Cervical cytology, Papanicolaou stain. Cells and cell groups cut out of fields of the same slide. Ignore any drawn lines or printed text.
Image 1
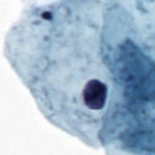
Finding: intermediate squamous cell(s)
Category: normal cellular component
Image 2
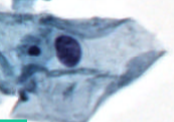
Finding: intermediate squamous cell(s)
Category: normal cellular component
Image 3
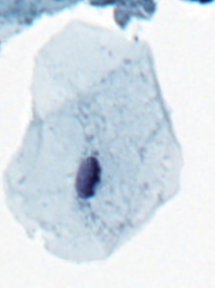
Finding: superficial squamous cell(s)
Category: normal cellular component
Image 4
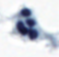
Finding: neutrophil(s)
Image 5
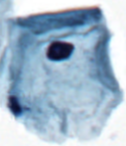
Finding: superficial squamous cell(s)
Category: normal cellular component
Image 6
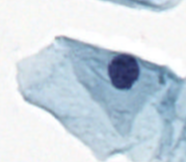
Finding: intermediate squamous cell(s)
Category: normal cellular component
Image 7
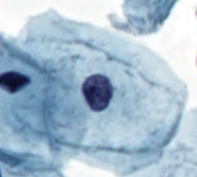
Finding: intermediate squamous cell(s)
Category: normal cellular component
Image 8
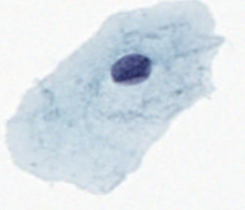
Finding: intermediate squamous cell(s)
Category: normal cellular component